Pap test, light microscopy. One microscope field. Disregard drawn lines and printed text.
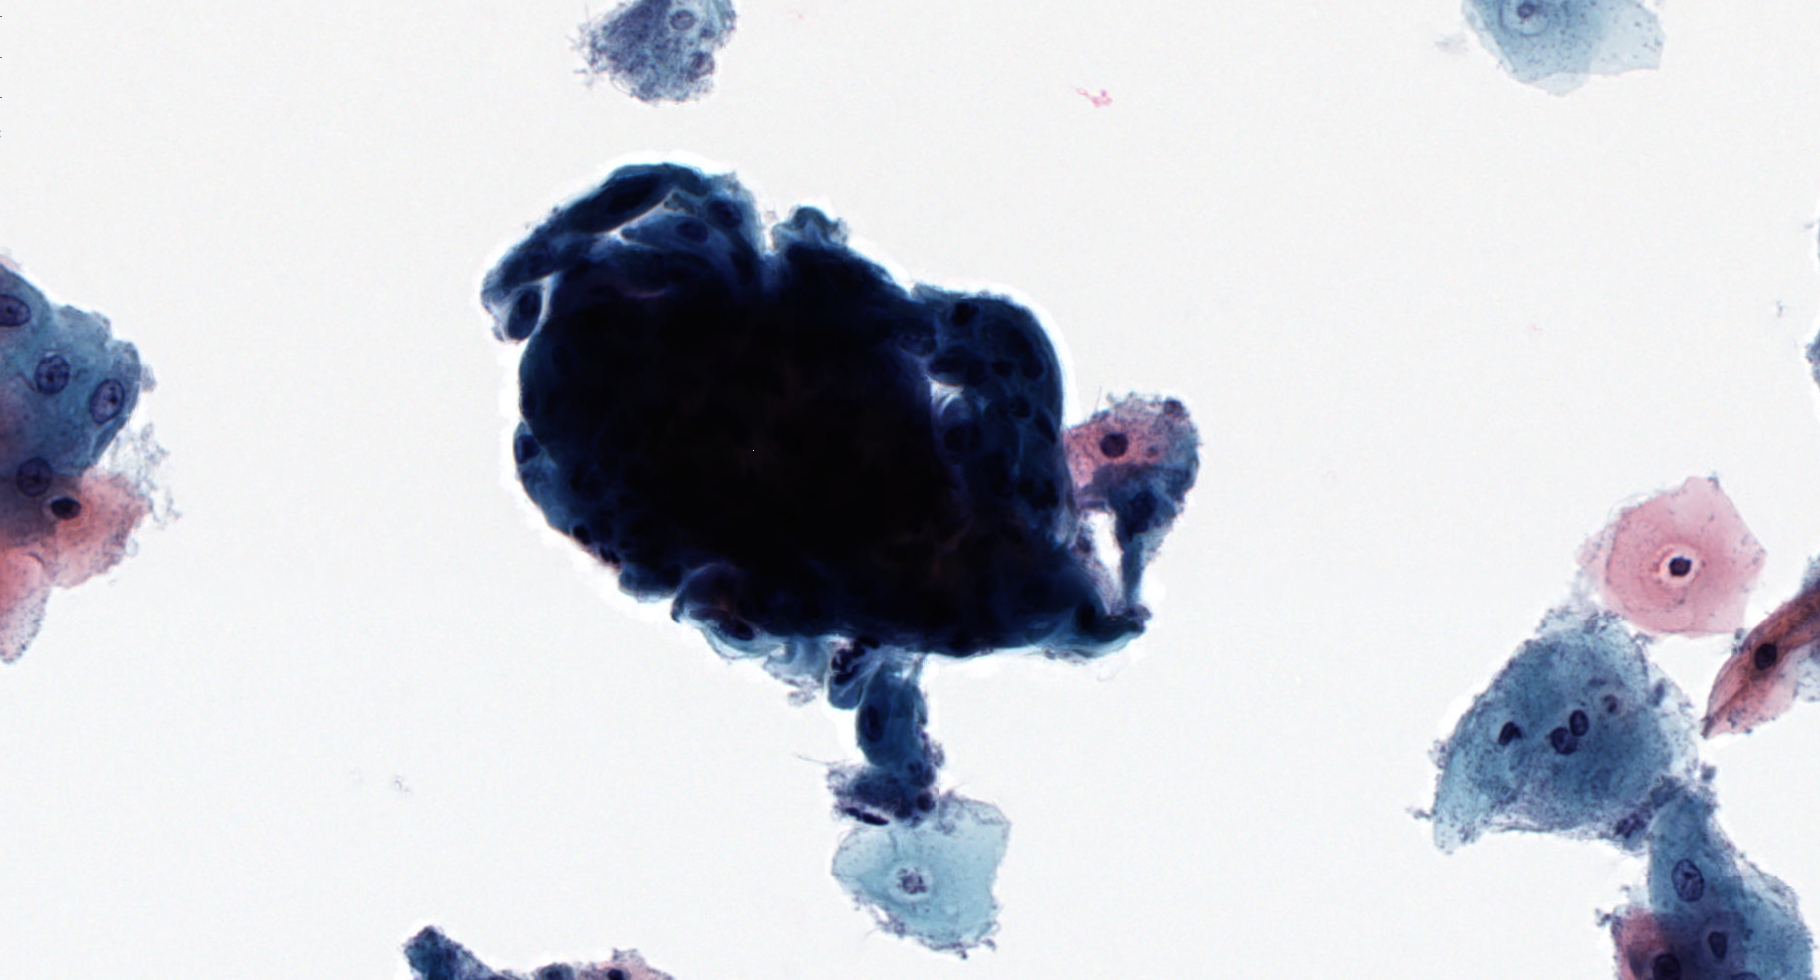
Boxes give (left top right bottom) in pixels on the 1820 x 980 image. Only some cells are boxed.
Squamous cell(s) with a perinuclear halo at (1518 418 1820 696)